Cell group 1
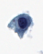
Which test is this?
Pap test, light microscopy.
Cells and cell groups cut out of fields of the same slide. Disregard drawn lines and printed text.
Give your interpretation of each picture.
LSIL.
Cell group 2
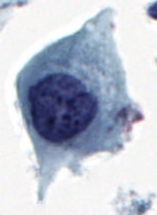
This shows HSIL.
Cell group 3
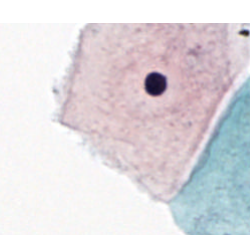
Superficial squamous cell(s).
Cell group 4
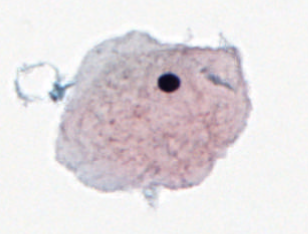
Seen here: superficial squamous cell(s) (category: normal cellular component).
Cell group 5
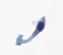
HSIL.